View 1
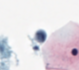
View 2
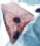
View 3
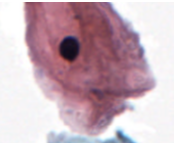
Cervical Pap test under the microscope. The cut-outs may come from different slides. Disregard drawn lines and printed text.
View 1: Trichomonas vaginalis
View 2: keratotic change
View 3: superficial squamous cell(s)